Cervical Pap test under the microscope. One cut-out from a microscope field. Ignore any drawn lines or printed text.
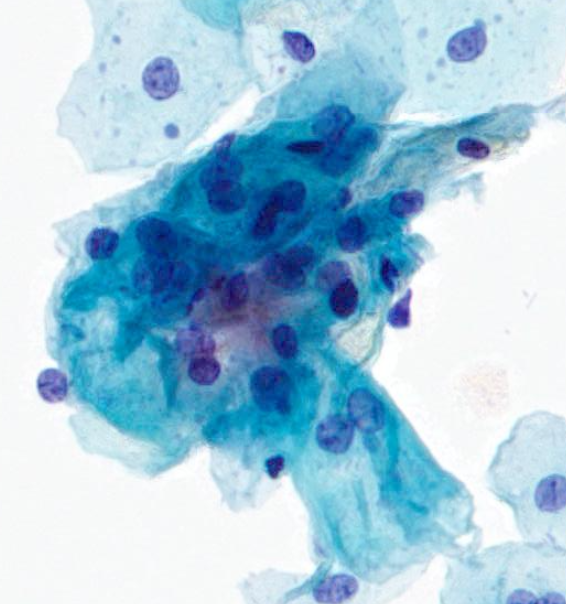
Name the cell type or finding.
Read as intermediate squamous cell(s).